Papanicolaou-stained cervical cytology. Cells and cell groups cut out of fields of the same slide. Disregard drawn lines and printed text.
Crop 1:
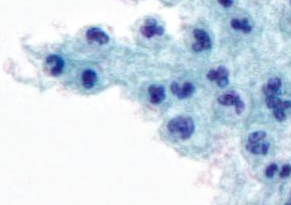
Read as polymorphonuclear neutrophil(s).
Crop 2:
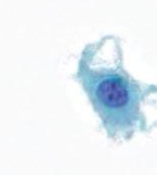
Squamous metaplasia. Category: non-neoplastic finding.
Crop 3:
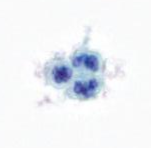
Interpretation: polymorphonuclear neutrophil(s).
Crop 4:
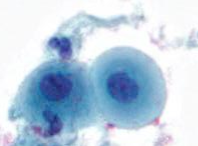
Interpretation: squamous metaplasia.
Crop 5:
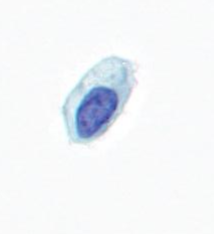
Read as high-grade squamous intraepithelial lesion (HSIL).